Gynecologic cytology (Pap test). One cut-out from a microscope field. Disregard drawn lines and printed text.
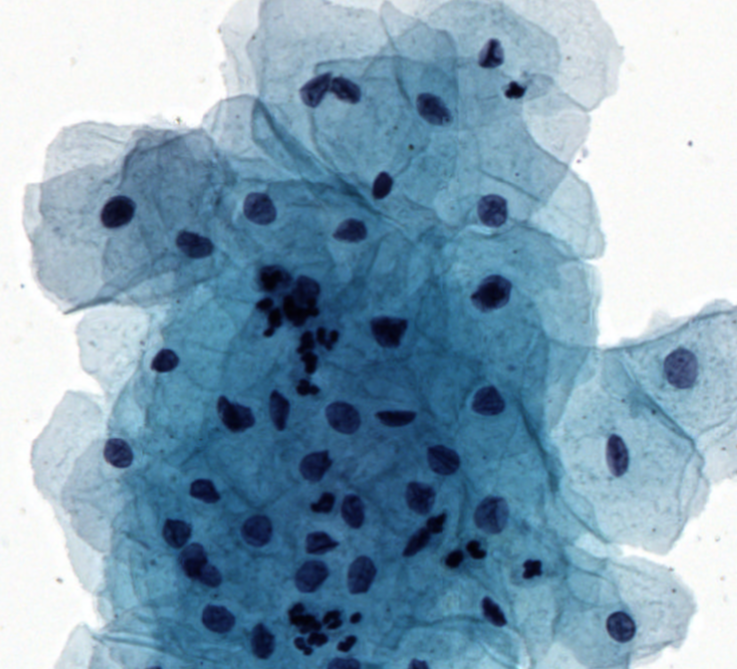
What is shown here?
Intermediate squamous cell(s). Category: normal cellular component.